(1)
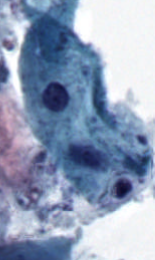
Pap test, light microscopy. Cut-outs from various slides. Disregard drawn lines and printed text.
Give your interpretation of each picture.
Seen here: intermediate squamous cell(s) (category: normal cellular component).
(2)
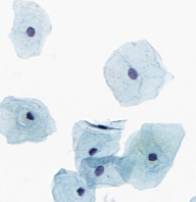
Interpretation: intermediate squamous cell(s).
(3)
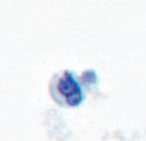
This shows polymorphonuclear neutrophil(s).
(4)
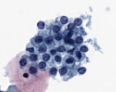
Read as endocervical glandular cell(s).
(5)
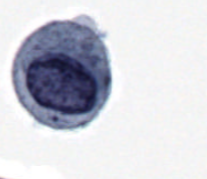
Interpretation: HSIL.
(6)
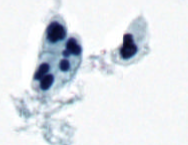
Read as polymorphonuclear neutrophil(s).